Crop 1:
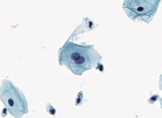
Papanicolaou-stained cervical cytology.
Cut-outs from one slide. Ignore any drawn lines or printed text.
Atypical squamous cells of undetermined significance (ASC-US).
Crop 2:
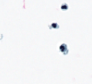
Polymorphonuclear neutrophil(s).
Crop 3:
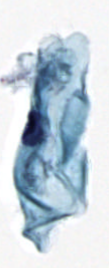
This shows intermediate squamous cell(s).
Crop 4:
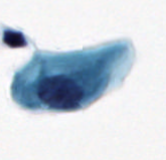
Read as squamous metaplasia.
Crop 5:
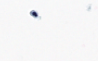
Read as polymorphonuclear neutrophil(s).
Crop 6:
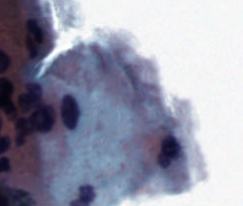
Intermediate squamous cell(s). Category: normal cellular component.